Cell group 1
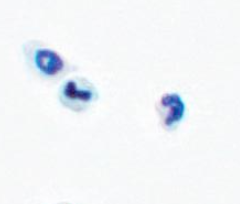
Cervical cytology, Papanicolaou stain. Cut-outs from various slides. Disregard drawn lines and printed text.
Finding: neutrophil(s)
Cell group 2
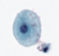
Finding: parabasal cell(s)
Category: normal cellular component
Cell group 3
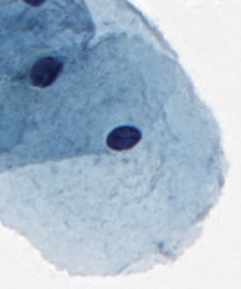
Finding: superficial squamous cell(s)
Category: normal cellular component
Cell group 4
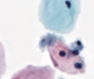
Finding: Trichomonas vaginalis
Category: organism